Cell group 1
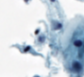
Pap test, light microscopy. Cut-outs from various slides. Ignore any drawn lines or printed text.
{"finding": "Trichomonas vaginalis", "category": "organism"}
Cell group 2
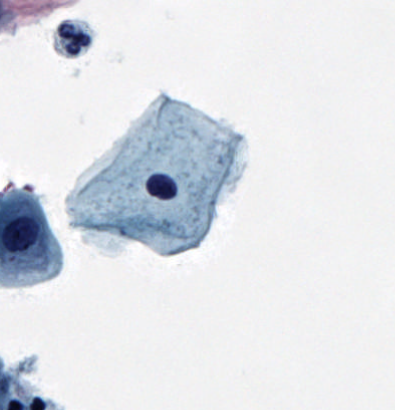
{"finding": "intermediate squamous cell(s)", "category": "normal cellular component"}
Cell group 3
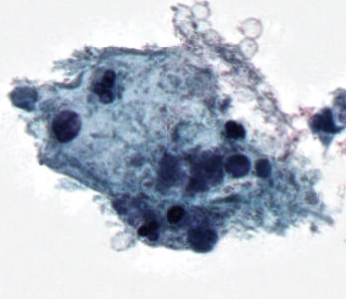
{"finding": "intermediate squamous cell(s)", "category": "normal cellular component"}
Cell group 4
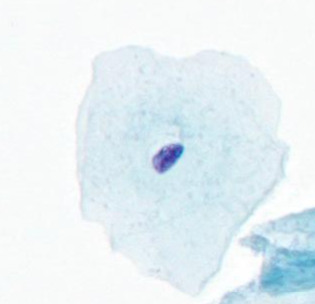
{"finding": "intermediate squamous cell(s)", "category": "normal cellular component"}
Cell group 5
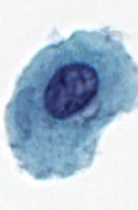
{"finding": "LSIL", "category": "epithelial cell abnormality, squamous"}
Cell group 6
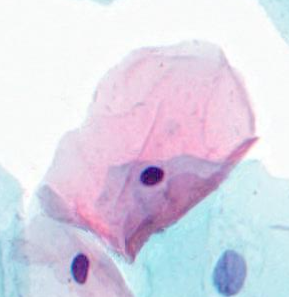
{"finding": "superficial squamous cell(s)", "category": "normal cellular component"}